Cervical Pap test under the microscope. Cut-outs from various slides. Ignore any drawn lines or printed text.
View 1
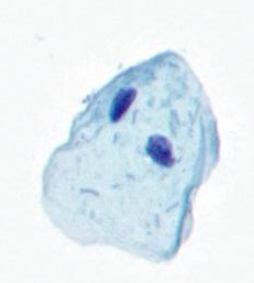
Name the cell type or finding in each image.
Intermediate squamous cell(s).
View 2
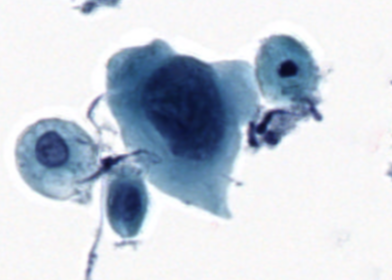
Seen here: HSIL (category: epithelial cell abnormality, squamous).
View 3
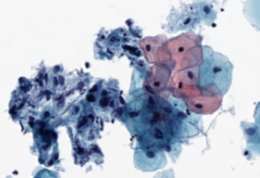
Fungal organisms morphologically consistent with Candida spp. Category: organism.
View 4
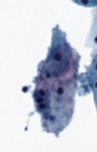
The finding here is shift in flora suggestive of bacterial vaginosis.
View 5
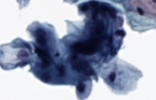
This shows squamous metaplasia.